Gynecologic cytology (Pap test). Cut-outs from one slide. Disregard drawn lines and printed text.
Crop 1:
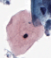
Superficial squamous cell(s).
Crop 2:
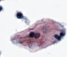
Superficial squamous cell(s).
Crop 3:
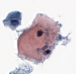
The finding here is superficial squamous cell(s).
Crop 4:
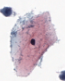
The finding here is superficial squamous cell(s).
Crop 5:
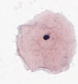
Seen here: superficial squamous cell(s) (category: normal cellular component).